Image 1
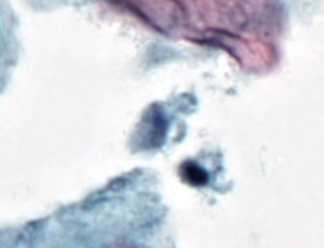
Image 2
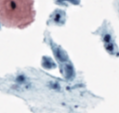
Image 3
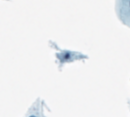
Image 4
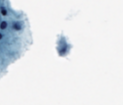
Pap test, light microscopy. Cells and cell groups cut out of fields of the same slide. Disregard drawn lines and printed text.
Image 1: Trichomonas vaginalis
Image 2: Trichomonas vaginalis
Image 3: Trichomonas vaginalis
Image 4: Trichomonas vaginalis